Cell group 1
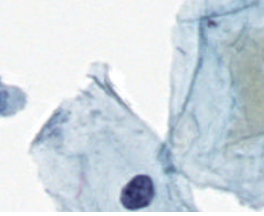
Gynecologic cytology (Pap test).
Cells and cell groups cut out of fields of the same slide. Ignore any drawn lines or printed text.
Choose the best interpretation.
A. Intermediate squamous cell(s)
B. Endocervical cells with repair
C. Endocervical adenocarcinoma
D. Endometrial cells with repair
A. Intermediate squamous cell(s)
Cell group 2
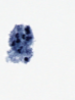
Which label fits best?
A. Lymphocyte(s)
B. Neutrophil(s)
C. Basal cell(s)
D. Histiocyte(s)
B. Neutrophil(s)
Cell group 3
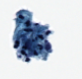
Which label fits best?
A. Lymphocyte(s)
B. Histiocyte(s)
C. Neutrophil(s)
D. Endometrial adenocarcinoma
C. Neutrophil(s)